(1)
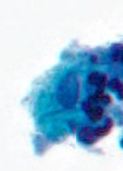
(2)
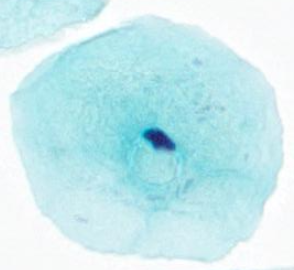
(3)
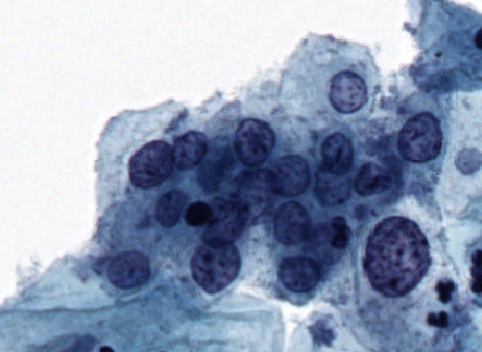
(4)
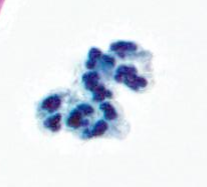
Cervical cytology, Papanicolaou stain.
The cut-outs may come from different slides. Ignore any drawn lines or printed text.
Image 1: squamous metaplasia
Image 2: superficial squamous cell(s)
Image 3: ASC-H
Image 4: polymorphonuclear neutrophil(s)